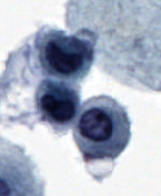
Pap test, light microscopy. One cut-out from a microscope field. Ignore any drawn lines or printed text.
Read as HSIL.